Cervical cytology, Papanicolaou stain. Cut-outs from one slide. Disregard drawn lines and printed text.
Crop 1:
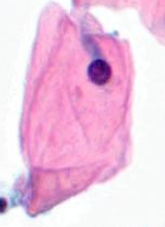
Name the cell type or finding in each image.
Read as superficial squamous cell(s).
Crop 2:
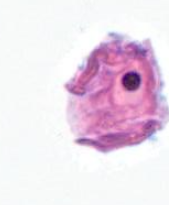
Interpretation: superficial squamous cell(s).
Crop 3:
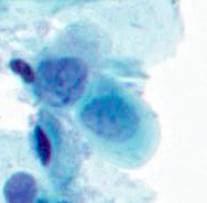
Read as HSIL.
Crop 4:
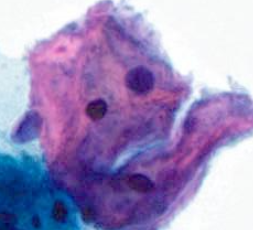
This shows superficial squamous cell(s).
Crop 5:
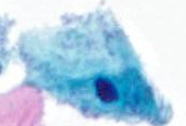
Shift in flora suggestive of bacterial vaginosis. Category: organism.